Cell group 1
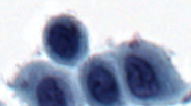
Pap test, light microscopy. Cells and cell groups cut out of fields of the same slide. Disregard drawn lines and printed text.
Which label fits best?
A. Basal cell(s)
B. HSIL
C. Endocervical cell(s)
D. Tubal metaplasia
B. HSIL
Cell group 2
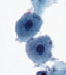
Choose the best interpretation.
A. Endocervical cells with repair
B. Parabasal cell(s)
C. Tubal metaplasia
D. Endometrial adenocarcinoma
B. Parabasal cell(s)